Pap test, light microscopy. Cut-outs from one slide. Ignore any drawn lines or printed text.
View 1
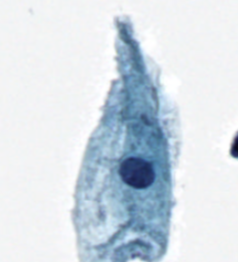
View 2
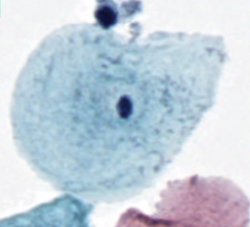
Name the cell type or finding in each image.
View 1: intermediate squamous cell(s)
View 2: superficial squamous cell(s)